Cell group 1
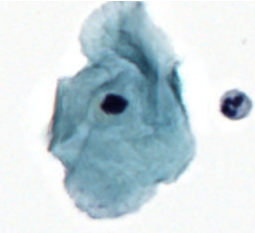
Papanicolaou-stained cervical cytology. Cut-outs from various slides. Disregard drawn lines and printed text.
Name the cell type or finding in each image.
Interpretation: superficial squamous cell(s).
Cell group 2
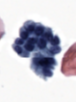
Endocervical glandular cell(s). Category: normal cellular component.
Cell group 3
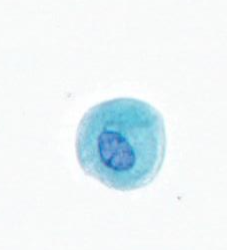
Read as parabasal cell(s).
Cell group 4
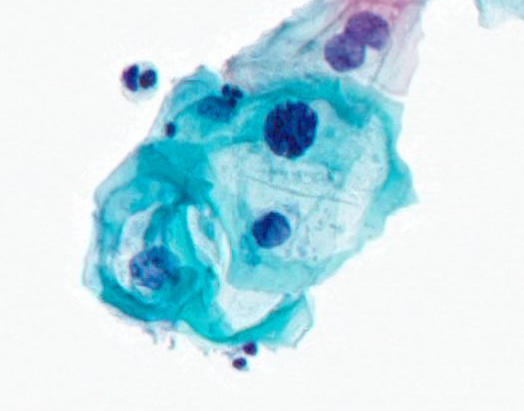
The finding here is low-grade squamous intraepithelial lesion (LSIL).
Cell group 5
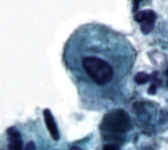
Read as parabasal cell(s).
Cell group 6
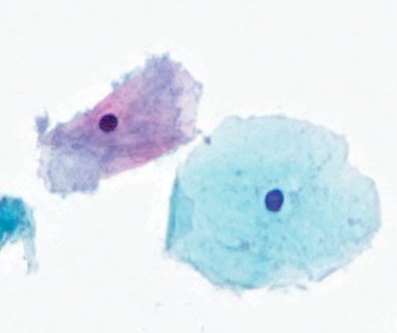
This shows superficial squamous cell(s).
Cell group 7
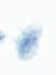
This shows Trichomonas vaginalis.
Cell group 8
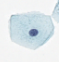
Intermediate squamous cell(s). Category: normal cellular component.